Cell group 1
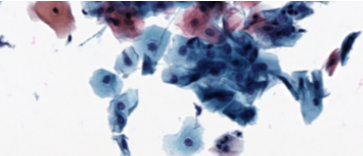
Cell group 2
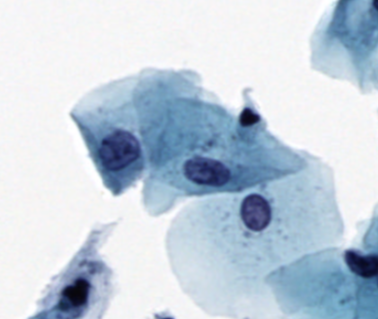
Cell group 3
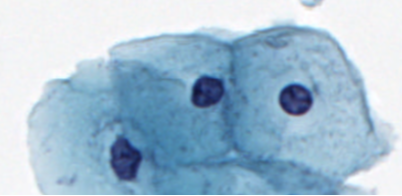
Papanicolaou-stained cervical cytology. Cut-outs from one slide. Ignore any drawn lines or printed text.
Cell group 1: Candida spp.
Cell group 2: intermediate squamous cell(s)
Cell group 3: intermediate squamous cell(s)